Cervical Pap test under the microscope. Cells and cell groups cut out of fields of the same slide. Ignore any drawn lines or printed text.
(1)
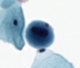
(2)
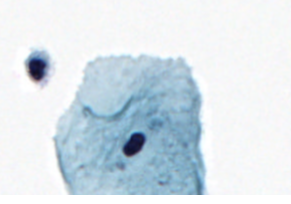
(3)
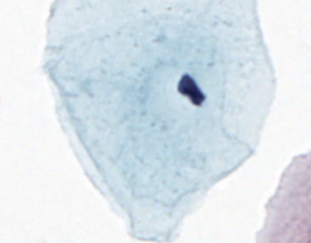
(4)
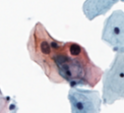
{"image_1": "LSIL", "image_2": "superficial squamous cell(s)", "image_3": "superficial squamous cell(s)", "image_4": "LSIL"}